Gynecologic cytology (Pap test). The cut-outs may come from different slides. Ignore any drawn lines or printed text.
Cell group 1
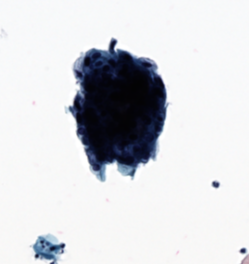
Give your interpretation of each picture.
Interpretation: LSIL.
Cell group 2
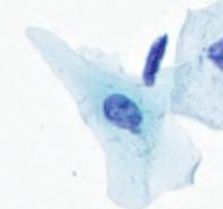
Intermediate squamous cell(s). Category: normal cellular component.
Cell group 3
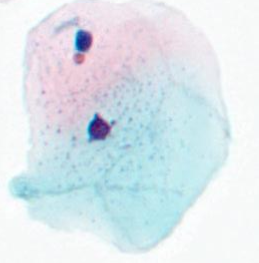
This shows superficial squamous cell(s).
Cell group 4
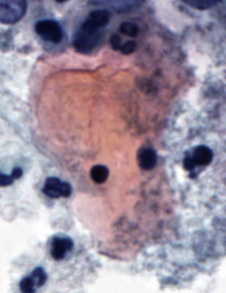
Read as superficial squamous cell(s).
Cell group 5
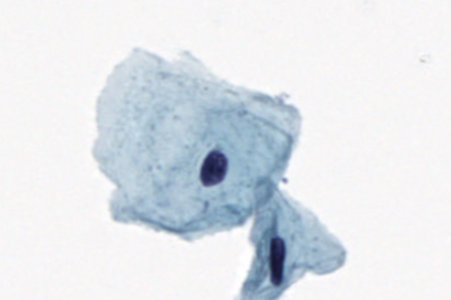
This shows intermediate squamous cell(s).